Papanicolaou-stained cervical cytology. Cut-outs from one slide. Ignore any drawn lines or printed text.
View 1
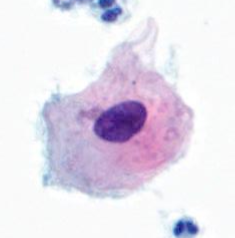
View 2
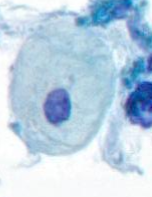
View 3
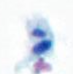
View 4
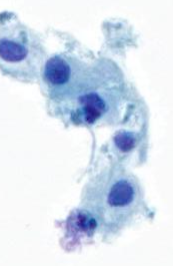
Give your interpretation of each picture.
View 1: atypical squamous cells, cannot exclude HSIL (ASC-H)
View 2: intermediate squamous cell(s)
View 3: polymorphonuclear neutrophil(s)
View 4: parabasal cell(s)